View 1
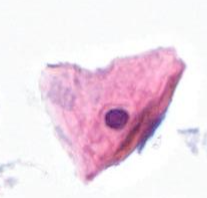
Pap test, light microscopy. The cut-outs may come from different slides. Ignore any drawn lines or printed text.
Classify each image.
Superficial squamous cell(s). Category: normal cellular component.
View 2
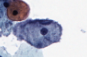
Interpretation: Gardnerella vaginalis.
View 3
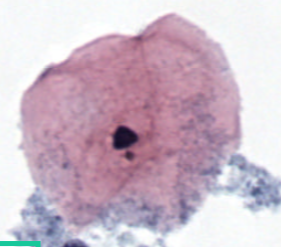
Superficial squamous cell(s).
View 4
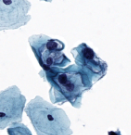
Seen here: LSIL (category: epithelial cell abnormality, squamous).
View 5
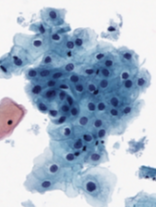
Read as squamous cell(s) with a perinuclear halo.